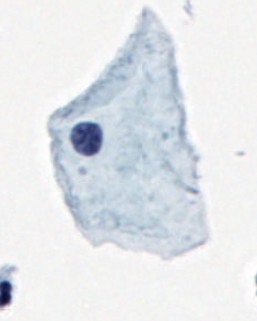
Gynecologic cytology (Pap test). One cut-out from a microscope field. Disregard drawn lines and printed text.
Intermediate squamous cell(s).